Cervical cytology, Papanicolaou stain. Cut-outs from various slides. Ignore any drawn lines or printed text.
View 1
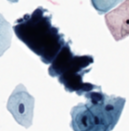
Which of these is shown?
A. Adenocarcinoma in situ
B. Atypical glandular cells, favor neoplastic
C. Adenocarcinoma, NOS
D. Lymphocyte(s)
A. Adenocarcinoma in situ
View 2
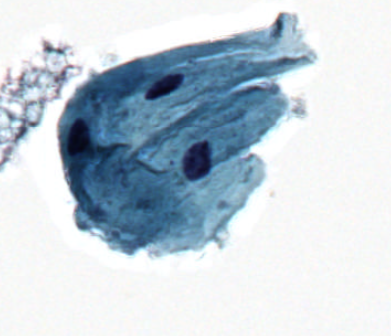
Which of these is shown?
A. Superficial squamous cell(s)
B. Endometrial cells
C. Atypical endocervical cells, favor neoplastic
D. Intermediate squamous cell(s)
D. Intermediate squamous cell(s)
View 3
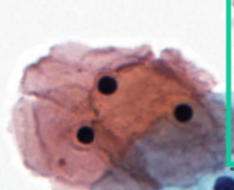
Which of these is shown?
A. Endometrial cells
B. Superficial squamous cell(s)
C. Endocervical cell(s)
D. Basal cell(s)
B. Superficial squamous cell(s)